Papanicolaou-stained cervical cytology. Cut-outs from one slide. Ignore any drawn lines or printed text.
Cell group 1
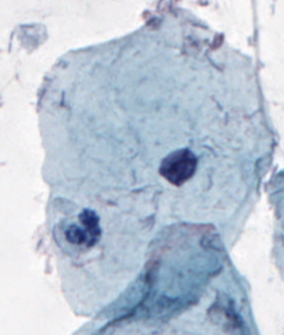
The finding here is intermediate squamous cell(s).
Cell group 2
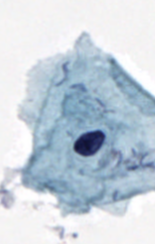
Seen here: intermediate squamous cell(s) (category: normal cellular component).
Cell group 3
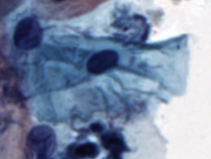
Intermediate squamous cell(s). Category: normal cellular component.